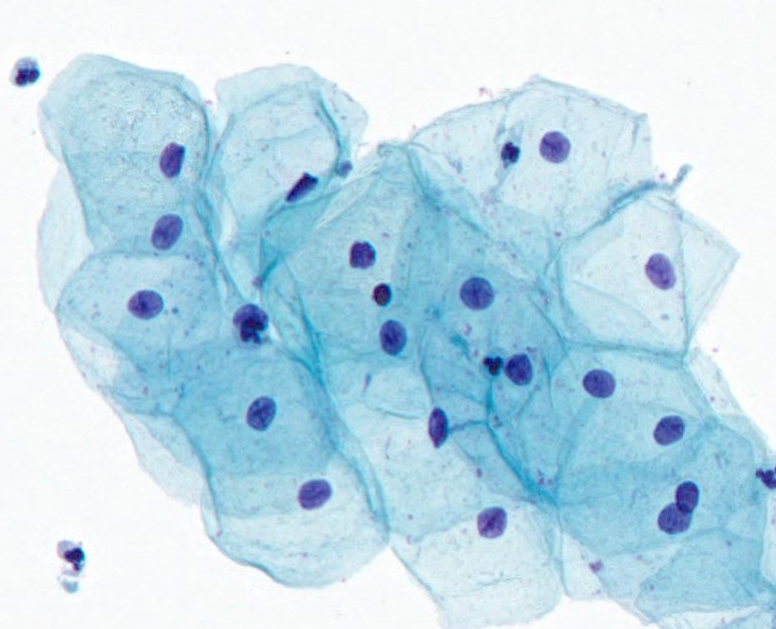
Pap test, light microscopy.
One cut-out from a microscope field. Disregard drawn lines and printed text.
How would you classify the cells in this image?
Read as intermediate squamous cell(s).